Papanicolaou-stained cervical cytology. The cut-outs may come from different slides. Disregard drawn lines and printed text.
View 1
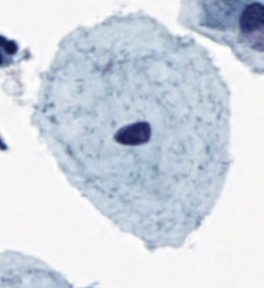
The finding here is superficial squamous cell(s).
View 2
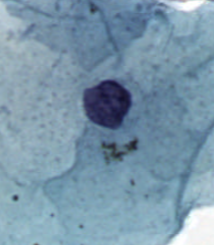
Interpretation: intermediate squamous cell(s).
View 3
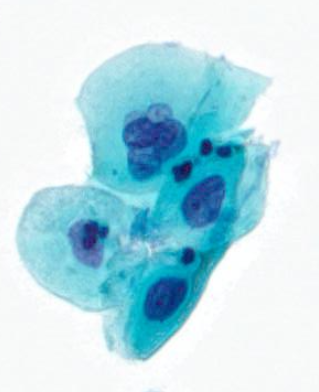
LSIL.
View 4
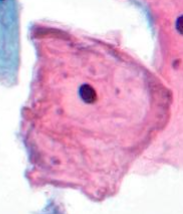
Superficial squamous cell(s).